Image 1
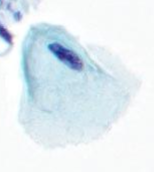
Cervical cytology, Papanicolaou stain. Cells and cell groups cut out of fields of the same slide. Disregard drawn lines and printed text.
Read as intermediate squamous cell(s).
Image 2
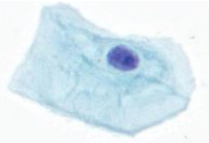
Read as intermediate squamous cell(s).
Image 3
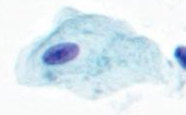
This shows ASC-US.
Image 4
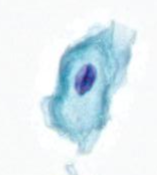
ASC-US.
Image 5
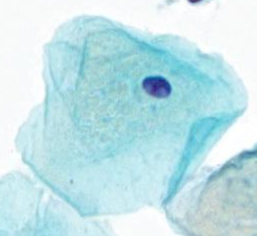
Intermediate squamous cell(s).